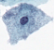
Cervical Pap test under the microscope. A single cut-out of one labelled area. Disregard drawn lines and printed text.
Interpretation: Gardnerella vaginalis (shift in flora suggestive of bacterial vaginosis).